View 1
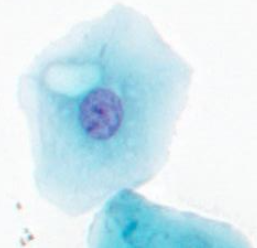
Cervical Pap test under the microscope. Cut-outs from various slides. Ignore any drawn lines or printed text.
Finding: intermediate squamous cell(s)
Category: normal cellular component
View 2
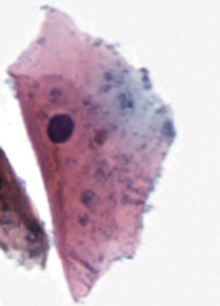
Finding: superficial squamous cell(s)
Category: normal cellular component
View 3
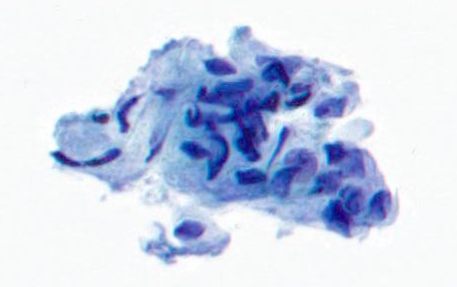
Finding: endocervical cell(s)
Category: normal cellular component
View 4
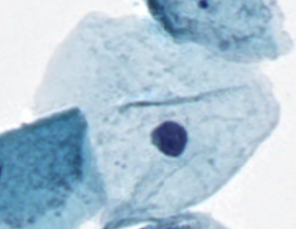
Finding: intermediate squamous cell(s)
Category: normal cellular component
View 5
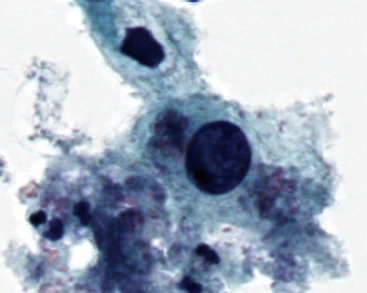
Finding: HSIL
Category: epithelial cell abnormality, squamous
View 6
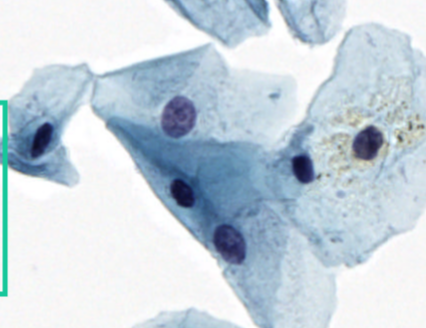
Finding: intermediate squamous cell(s)
Category: normal cellular component
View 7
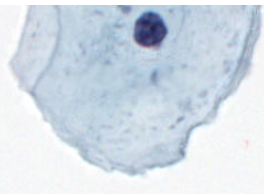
Finding: intermediate squamous cell(s)
Category: normal cellular component
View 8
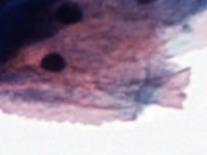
Finding: superficial squamous cell(s)
Category: normal cellular component